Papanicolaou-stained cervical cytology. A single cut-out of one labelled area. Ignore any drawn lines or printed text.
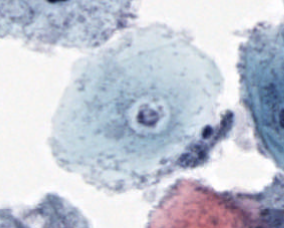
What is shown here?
The finding here is squamous cell(s) with a perinuclear halo.